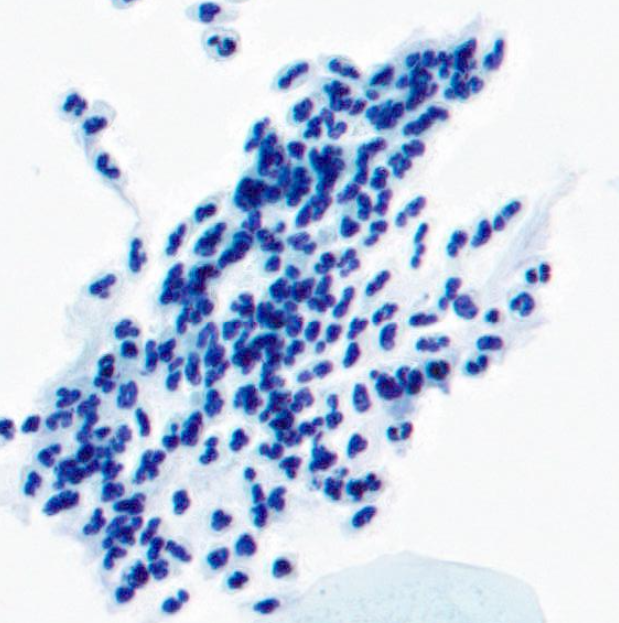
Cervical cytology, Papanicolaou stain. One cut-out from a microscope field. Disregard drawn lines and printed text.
Read as polymorphonuclear neutrophil(s).